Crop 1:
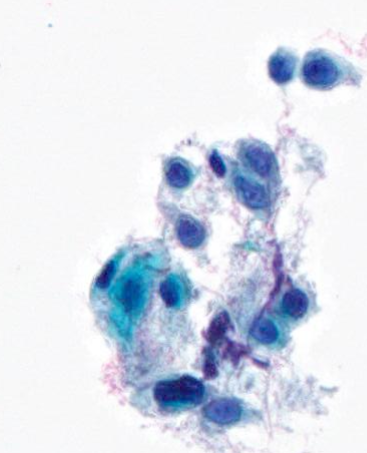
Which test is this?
Gynecologic cytology (Pap test).
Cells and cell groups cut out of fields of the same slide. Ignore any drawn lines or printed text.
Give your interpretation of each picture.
Interpretation: high-grade squamous intraepithelial lesion (HSIL).
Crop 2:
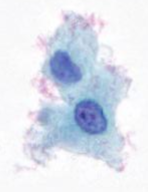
Seen here: LSIL (category: epithelial cell abnormality, squamous).
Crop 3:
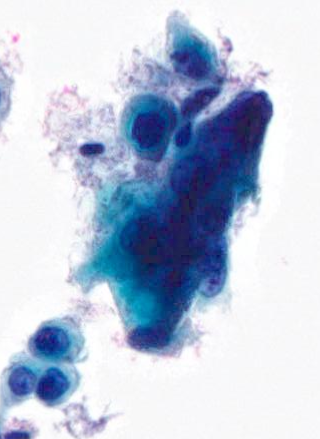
The finding here is high-grade squamous intraepithelial lesion (HSIL).
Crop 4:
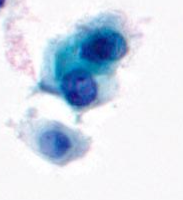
High-grade squamous intraepithelial lesion (HSIL).
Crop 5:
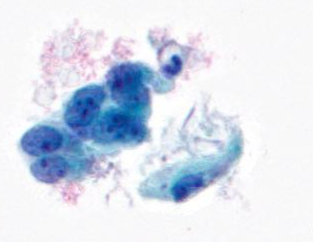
This shows high-grade squamous intraepithelial lesion (HSIL).
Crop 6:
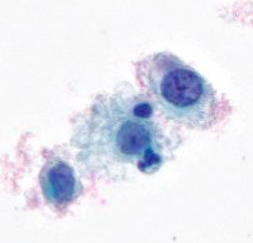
The finding here is high-grade squamous intraepithelial lesion (HSIL).
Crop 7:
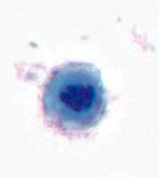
This shows high-grade squamous intraepithelial lesion (HSIL).
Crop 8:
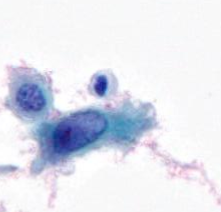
High-grade squamous intraepithelial lesion (HSIL). Category: epithelial cell abnormality, squamous.